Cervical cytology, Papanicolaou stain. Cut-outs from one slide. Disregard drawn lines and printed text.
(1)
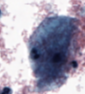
Finding: shift in flora suggestive of bacterial vaginosis
Category: organism
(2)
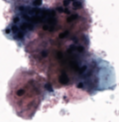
Finding: shift in flora suggestive of bacterial vaginosis
Category: organism
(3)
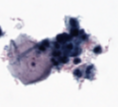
Finding: shift in flora suggestive of bacterial vaginosis
Category: organism
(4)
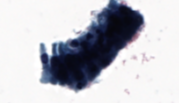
Finding: endocervical glandular cell(s)
Category: normal cellular component
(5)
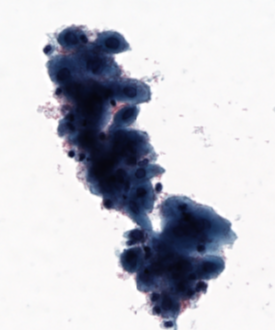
Finding: cellular changes consistent with herpes simplex virus
Category: organism
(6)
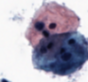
Finding: shift in flora suggestive of bacterial vaginosis
Category: organism
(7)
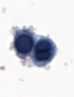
Finding: cellular changes consistent with herpes simplex virus
Category: organism
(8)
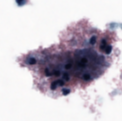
Finding: shift in flora suggestive of bacterial vaginosis
Category: organism